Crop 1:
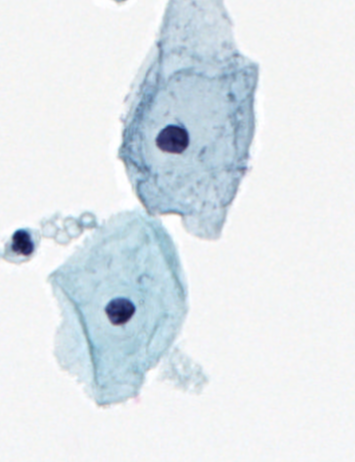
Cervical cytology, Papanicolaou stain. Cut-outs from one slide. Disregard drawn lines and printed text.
This shows intermediate squamous cell(s).
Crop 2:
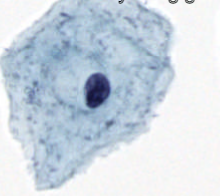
Intermediate squamous cell(s). Category: normal cellular component.
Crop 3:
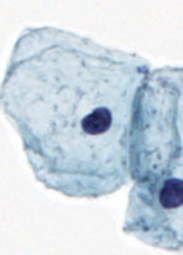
Intermediate squamous cell(s). Category: normal cellular component.
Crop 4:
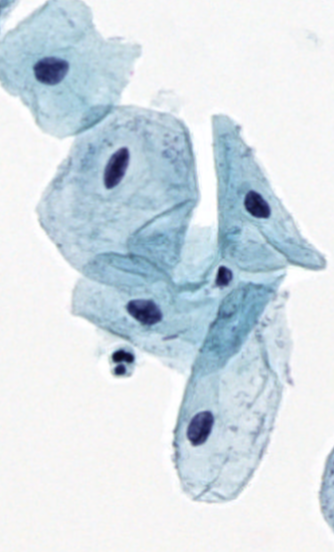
The finding here is intermediate squamous cell(s).
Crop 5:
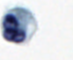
Interpretation: neutrophil(s).